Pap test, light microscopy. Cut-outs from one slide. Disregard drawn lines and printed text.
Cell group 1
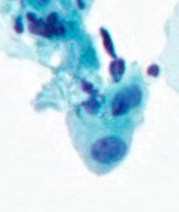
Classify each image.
Squamous metaplasia.
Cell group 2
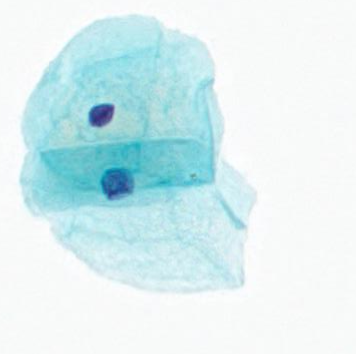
Seen here: intermediate squamous cell(s) (category: normal cellular component).